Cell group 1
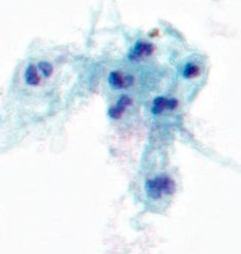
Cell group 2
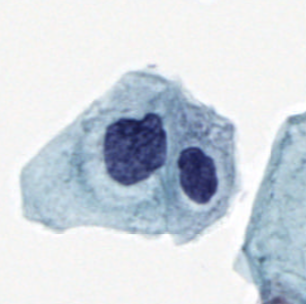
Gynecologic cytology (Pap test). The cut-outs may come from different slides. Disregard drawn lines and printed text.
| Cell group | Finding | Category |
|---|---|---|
| 1 | neutrophil(s) | - |
| 2 | low-grade squamous intraepithelial lesion (LSIL) | epithelial cell abnormality, squamous |